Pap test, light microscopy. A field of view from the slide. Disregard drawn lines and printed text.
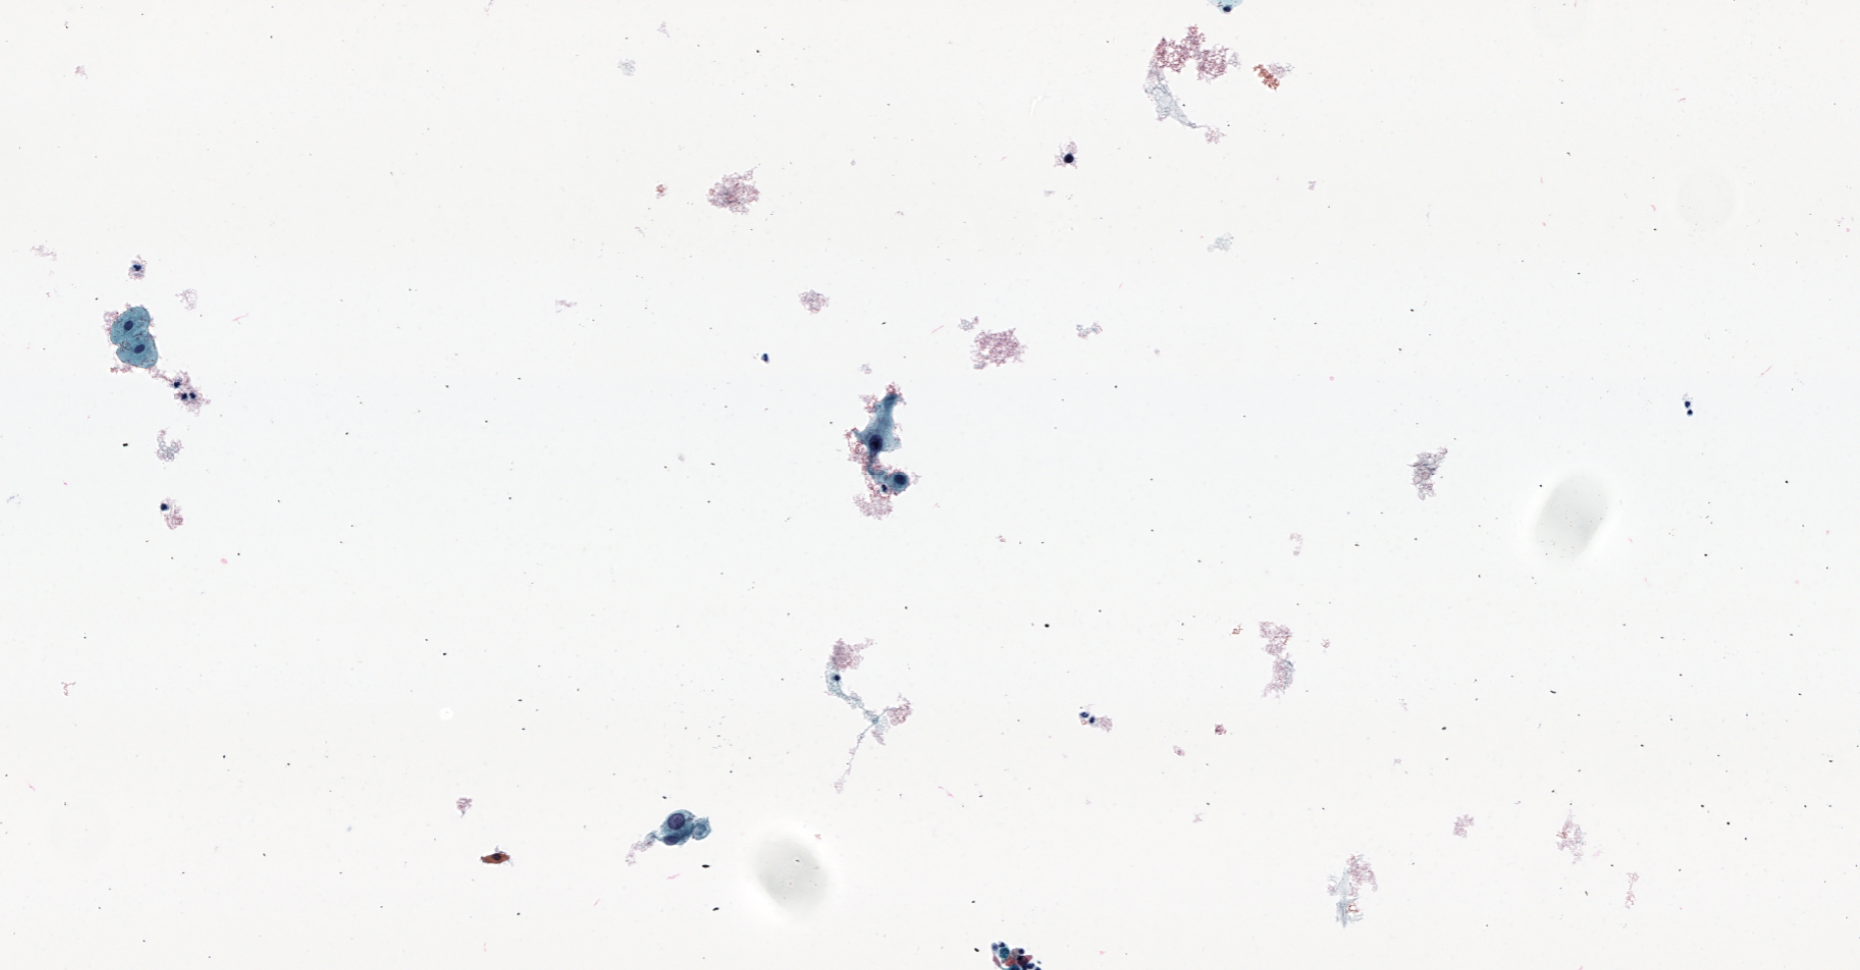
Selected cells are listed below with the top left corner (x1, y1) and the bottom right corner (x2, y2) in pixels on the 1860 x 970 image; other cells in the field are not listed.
1. Squamous metaplasia: x1=87, y1=274, x2=226, y2=409
2. High-grade squamous intraepithelial lesion (HSIL): x1=629, y1=782, x2=733, y2=873
3. Atypical squamous cells of undetermined significance (ASC-US): x1=794, y1=362, x2=984, y2=556
4. ASC-H: x1=1046, y1=132, x2=1130, y2=201